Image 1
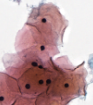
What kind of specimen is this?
Cervical Pap test under the microscope.
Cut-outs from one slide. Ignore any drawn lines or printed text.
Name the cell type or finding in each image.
Interpretation: superficial squamous cell(s).
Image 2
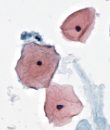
The finding here is superficial squamous cell(s).
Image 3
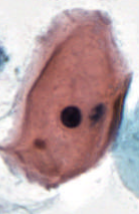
Superficial squamous cell(s). Category: normal cellular component.
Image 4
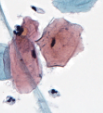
Superficial squamous cell(s).
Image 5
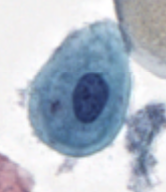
Read as parabasal cell(s).